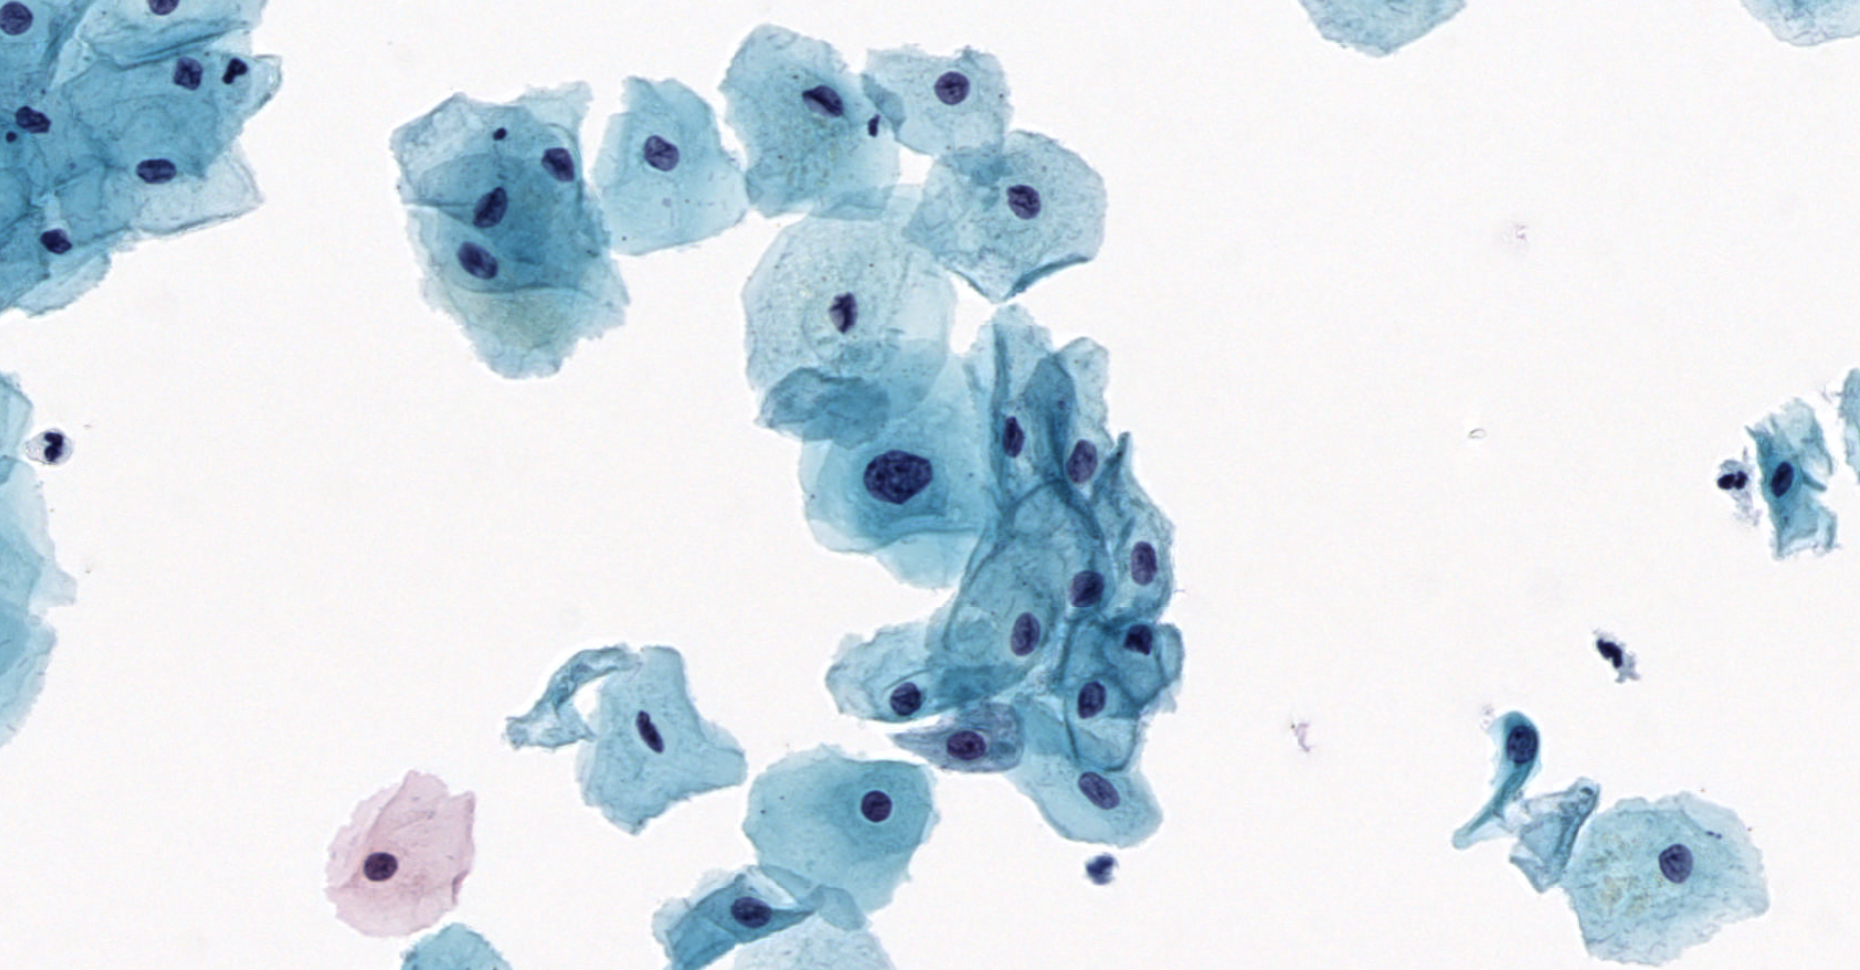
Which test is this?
Cervical Pap test under the microscope.
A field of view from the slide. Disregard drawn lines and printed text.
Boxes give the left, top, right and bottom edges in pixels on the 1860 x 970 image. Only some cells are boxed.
1. Intermediate squamous cell(s): left=0, top=0, right=297, bottom=278
2. Intermediate squamous cell(s): left=312, top=759, right=503, bottom=960
3. Intermediate squamous cell(s): left=341, top=77, right=642, bottom=379
4. Intermediate squamous cell(s): left=729, top=735, right=951, bottom=911
5. Intermediate squamous cell(s): left=830, top=12, right=1202, bottom=302
6. Intermediate squamous cell(s): left=990, top=473, right=1268, bottom=779
7. Intermediate squamous cell(s): left=1536, top=742, right=1783, bottom=970